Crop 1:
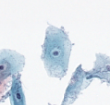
Cervical Pap test under the microscope.
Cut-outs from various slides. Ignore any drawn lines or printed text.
Squamous cell(s) with a perinuclear halo.
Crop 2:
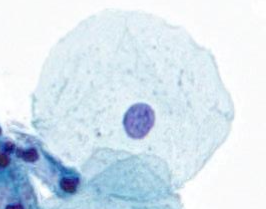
Intermediate squamous cell(s). Category: normal cellular component.
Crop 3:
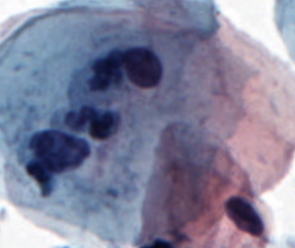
Seen here: superficial squamous cell(s) (category: normal cellular component).
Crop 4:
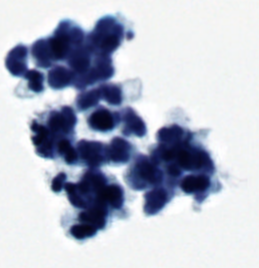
Interpretation: neutrophil(s).
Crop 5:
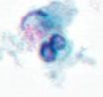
Neutrophil(s).